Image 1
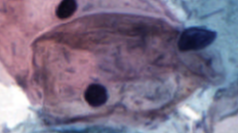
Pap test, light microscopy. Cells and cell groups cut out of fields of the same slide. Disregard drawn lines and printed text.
Interpretation: superficial squamous cell(s).
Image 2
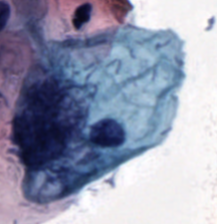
Intermediate squamous cell(s).
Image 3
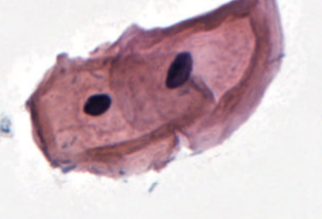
The finding here is superficial squamous cell(s).
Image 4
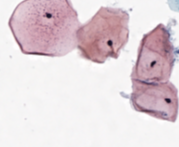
The finding here is superficial squamous cell(s).
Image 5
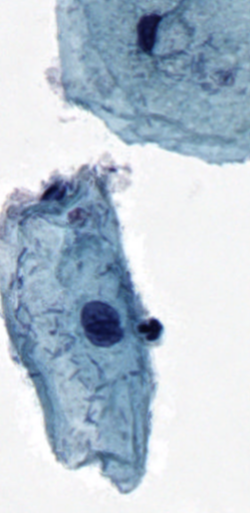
This shows intermediate squamous cell(s).
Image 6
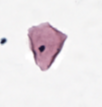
Superficial squamous cell(s). Category: normal cellular component.
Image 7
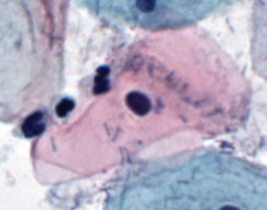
Superficial squamous cell(s).
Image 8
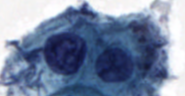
Atypical squamous cells of undetermined significance (ASC-US). Category: epithelial cell abnormality, squamous.